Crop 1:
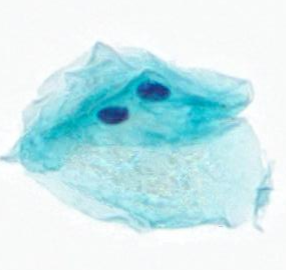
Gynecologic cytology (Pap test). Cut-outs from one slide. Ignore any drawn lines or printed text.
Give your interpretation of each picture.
Interpretation: intermediate squamous cell(s).
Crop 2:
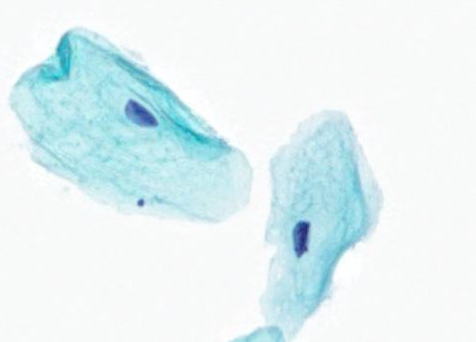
Seen here: intermediate squamous cell(s) (category: normal cellular component).